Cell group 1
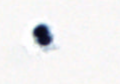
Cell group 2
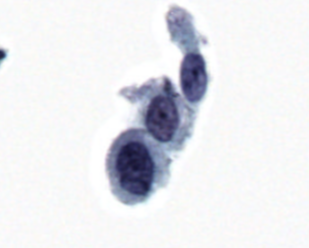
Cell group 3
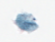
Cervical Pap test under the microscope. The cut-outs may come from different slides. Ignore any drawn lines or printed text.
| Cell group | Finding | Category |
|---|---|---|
| 1 | polymorphonuclear neutrophil(s) | - |
| 2 | HSIL | epithelial cell abnormality, squamous |
| 3 | Trichomonas vaginalis | organism |